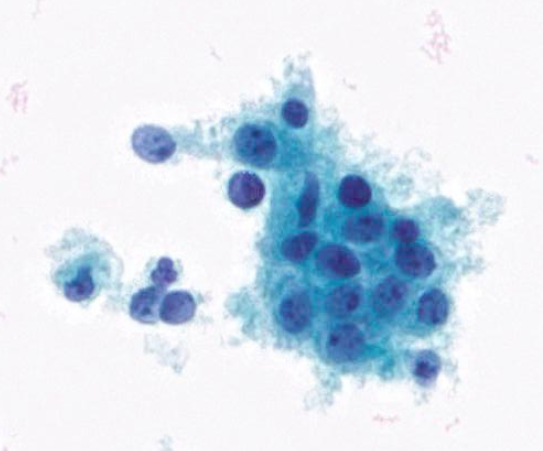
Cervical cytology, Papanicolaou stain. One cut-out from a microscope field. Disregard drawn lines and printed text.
Finding: atypical glandular cells, favor neoplastic
Category: epithelial cell abnormality, glandular